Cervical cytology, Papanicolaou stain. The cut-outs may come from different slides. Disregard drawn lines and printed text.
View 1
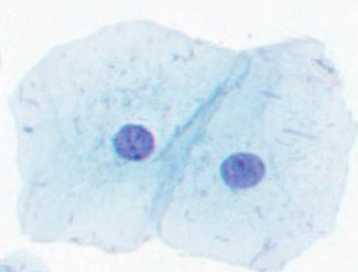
{"finding": "intermediate squamous cell(s)", "category": "normal cellular component"}
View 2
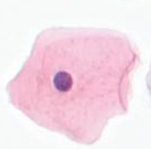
{"finding": "superficial squamous cell(s)", "category": "normal cellular component"}
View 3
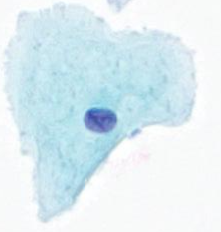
{"finding": "intermediate squamous cell(s)", "category": "normal cellular component"}
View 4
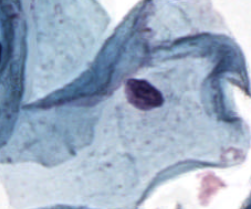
{"finding": "intermediate squamous cell(s)", "category": "normal cellular component"}
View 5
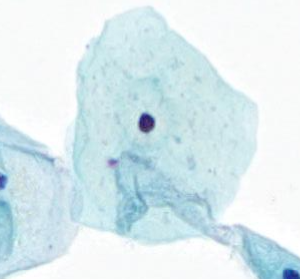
{"finding": "superficial squamous cell(s)", "category": "normal cellular component"}
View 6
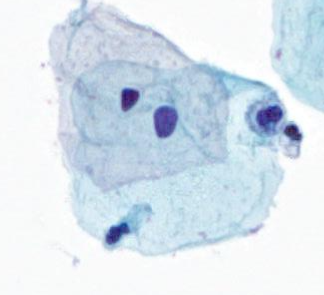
{"finding": "intermediate squamous cell(s)", "category": "normal cellular component"}
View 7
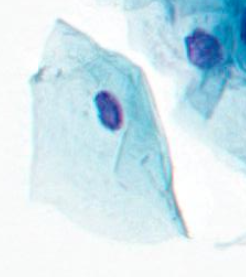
{"finding": "superficial squamous cell(s)", "category": "normal cellular component"}
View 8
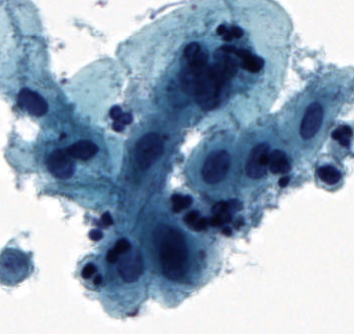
{"finding": "parabasal cell(s)", "category": "normal cellular component"}